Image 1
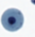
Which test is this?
Cervical Pap test under the microscope.
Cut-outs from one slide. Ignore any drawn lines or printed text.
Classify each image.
Interpretation: parabasal cell(s).
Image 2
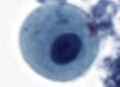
Parabasal cell(s). Category: normal cellular component.
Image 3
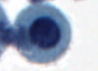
This shows parabasal cell(s).
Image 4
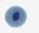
This shows parabasal cell(s).